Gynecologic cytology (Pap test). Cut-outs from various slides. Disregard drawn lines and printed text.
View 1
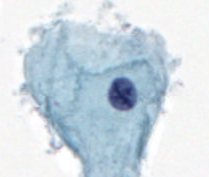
Finding: intermediate squamous cell(s)
Category: normal cellular component
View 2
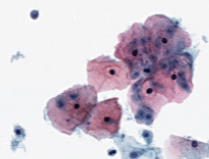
Finding: shift in flora suggestive of bacterial vaginosis
Category: organism
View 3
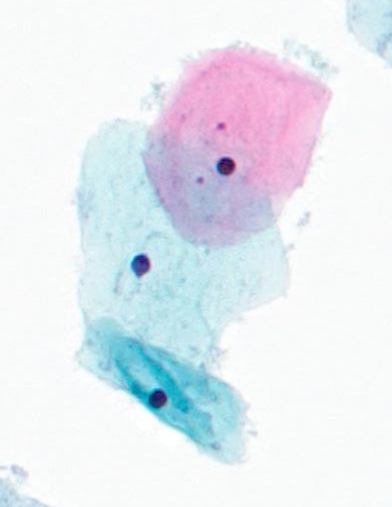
Finding: superficial squamous cell(s)
Category: normal cellular component
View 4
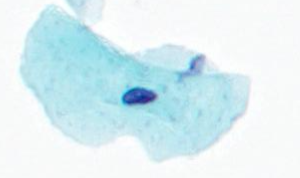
Finding: intermediate squamous cell(s)
Category: normal cellular component
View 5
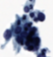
Finding: high-grade squamous intraepithelial lesion (HSIL)
Category: epithelial cell abnormality, squamous
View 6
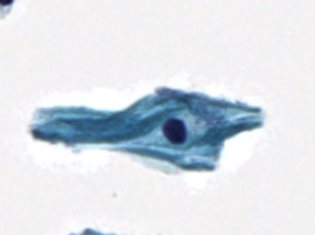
Finding: intermediate squamous cell(s)
Category: normal cellular component